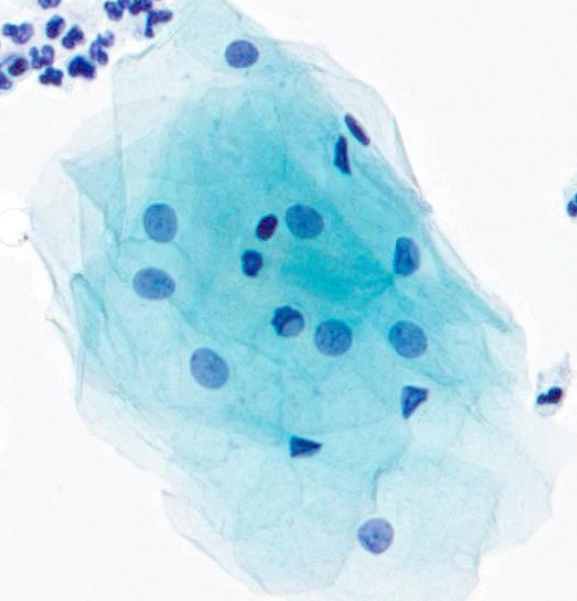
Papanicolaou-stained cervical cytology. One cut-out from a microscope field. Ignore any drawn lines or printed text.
Intermediate squamous cell(s). Category: normal cellular component.